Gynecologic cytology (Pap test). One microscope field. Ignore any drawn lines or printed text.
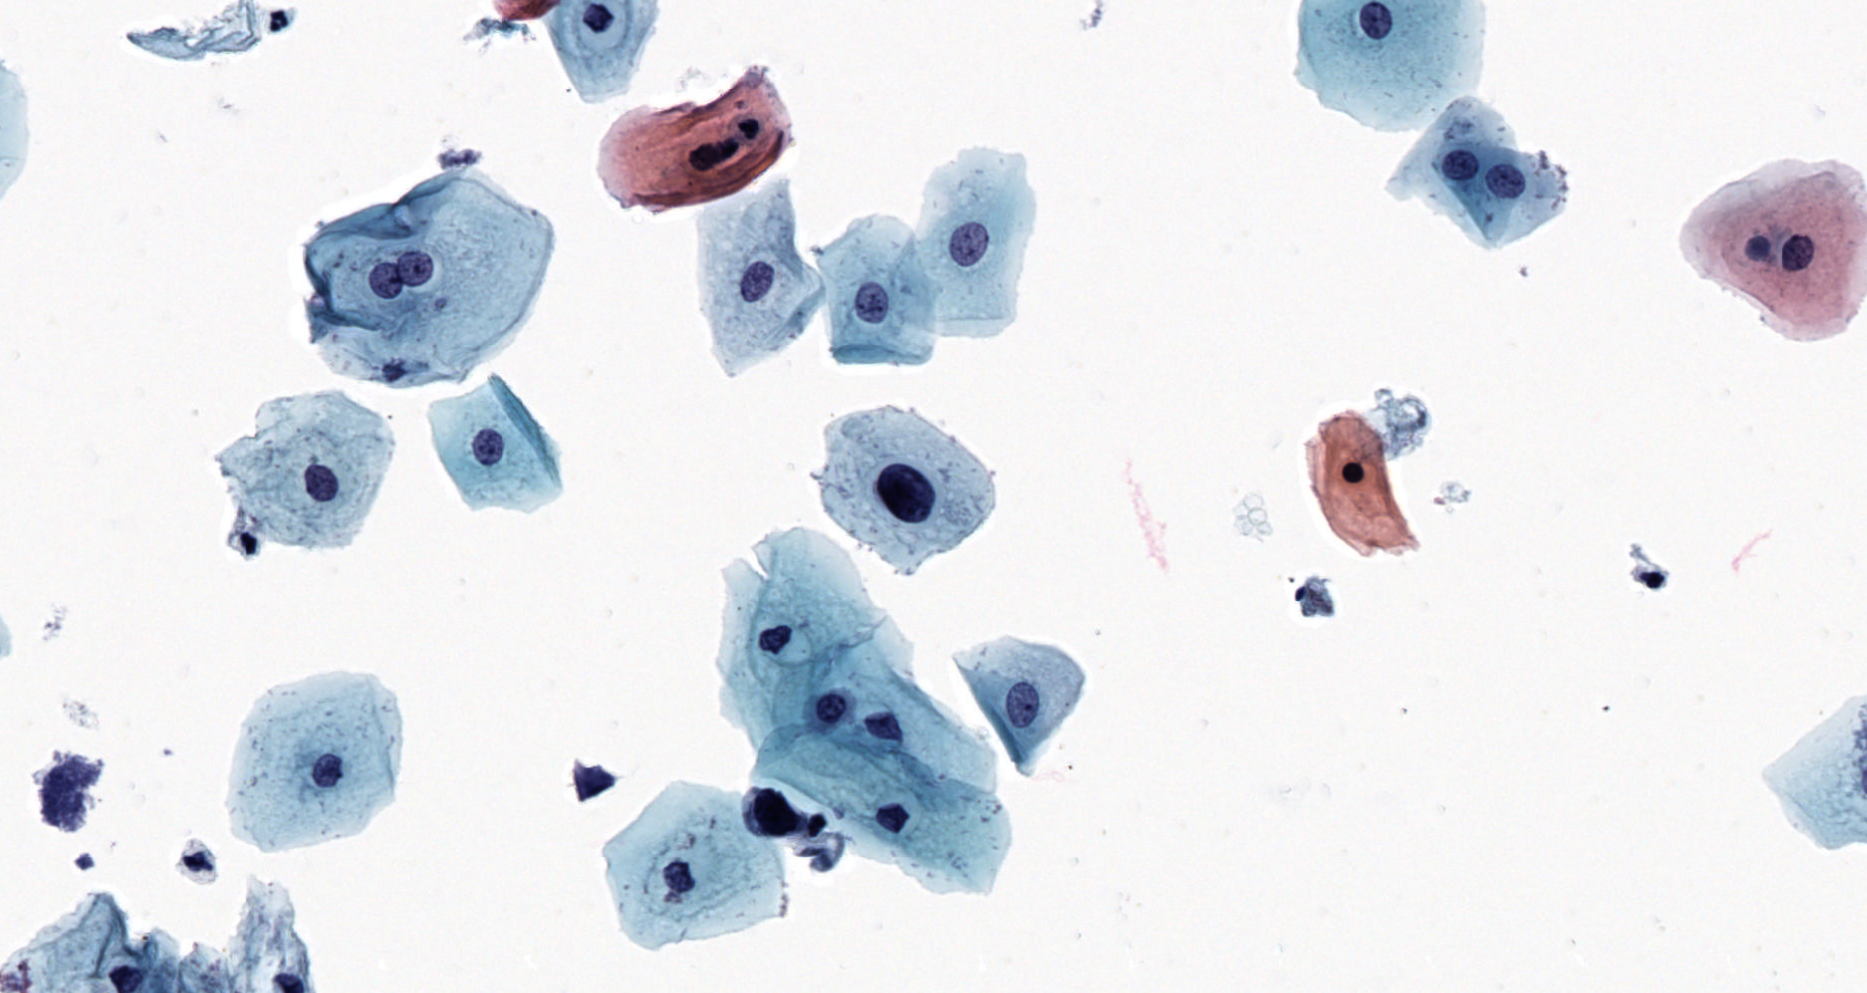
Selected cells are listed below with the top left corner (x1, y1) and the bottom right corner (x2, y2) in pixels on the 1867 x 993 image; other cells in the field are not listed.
- x1=1296, y1=363, x2=1467, y2=597: superficial squamous cell(s)